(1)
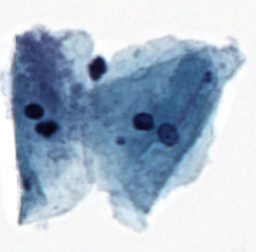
Gynecologic cytology (Pap test).
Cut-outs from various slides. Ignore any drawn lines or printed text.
Seen here: intermediate squamous cell(s) (category: normal cellular component).
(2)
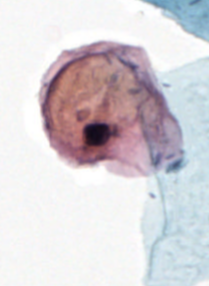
This shows superficial squamous cell(s).
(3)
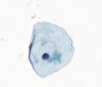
This shows superficial squamous cell(s).
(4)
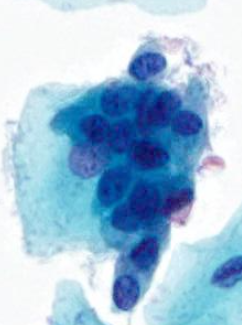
Read as endocervical glandular cell(s).
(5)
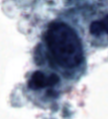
Endocervical cells with repair. Category: non-neoplastic finding.